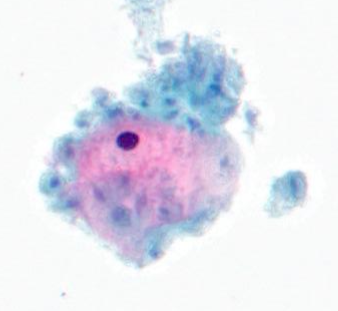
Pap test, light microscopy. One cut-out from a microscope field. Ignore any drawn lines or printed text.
Interpretation: Trichomonas vaginalis.